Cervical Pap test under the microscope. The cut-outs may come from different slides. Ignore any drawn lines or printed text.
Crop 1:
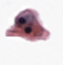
Seen here: keratotic change (category: non-neoplastic finding).
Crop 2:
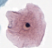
The finding here is superficial squamous cell(s).
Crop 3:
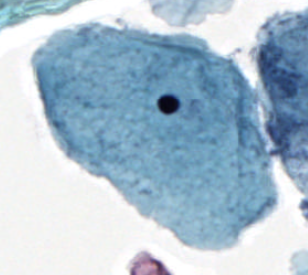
The finding here is superficial squamous cell(s).